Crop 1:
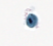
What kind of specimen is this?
Pap test, light microscopy.
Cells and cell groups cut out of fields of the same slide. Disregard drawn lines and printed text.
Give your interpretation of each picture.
Squamous metaplasia. Category: non-neoplastic finding.
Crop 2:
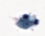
Squamous metaplasia.
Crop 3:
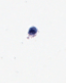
Neutrophil(s).
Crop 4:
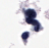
The finding here is ASC-H.